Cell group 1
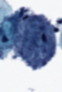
Gynecologic cytology (Pap test).
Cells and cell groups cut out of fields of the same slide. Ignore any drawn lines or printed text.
Shift in flora suggestive of bacterial vaginosis.
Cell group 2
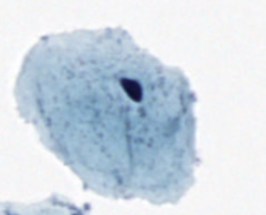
Read as superficial squamous cell(s).
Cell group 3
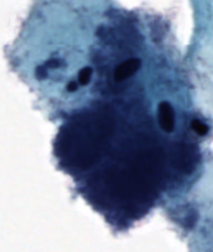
The finding here is shift in flora suggestive of bacterial vaginosis.
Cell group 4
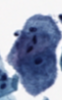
Shift in flora suggestive of bacterial vaginosis.
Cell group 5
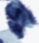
The finding here is shift in flora suggestive of bacterial vaginosis.
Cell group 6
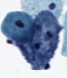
This shows shift in flora suggestive of bacterial vaginosis.